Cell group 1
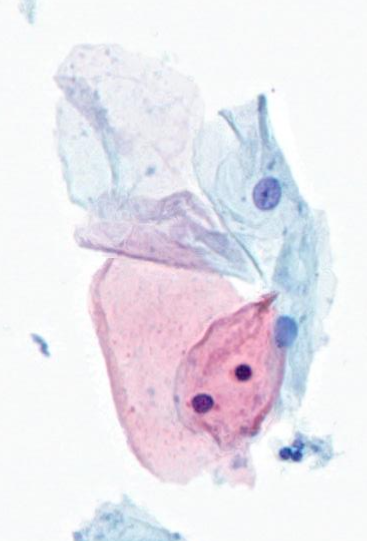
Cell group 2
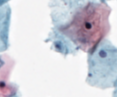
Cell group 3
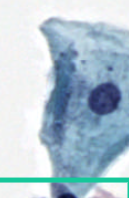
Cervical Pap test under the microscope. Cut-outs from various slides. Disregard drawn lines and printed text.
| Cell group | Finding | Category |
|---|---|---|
| 1 | superficial squamous cell(s) | normal cellular component |
| 2 | Trichomonas vaginalis | organism |
| 3 | intermediate squamous cell(s) | normal cellular component |